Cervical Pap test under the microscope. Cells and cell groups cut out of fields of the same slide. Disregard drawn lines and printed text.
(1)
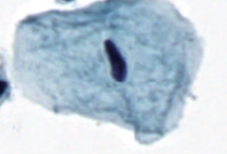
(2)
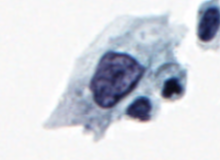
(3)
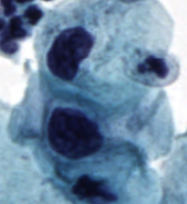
Image 1: superficial squamous cell(s)
Image 2: LSIL
Image 3: LSIL